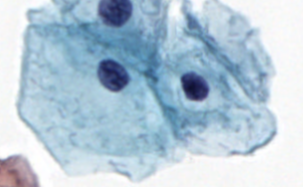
Cervical cytology, Papanicolaou stain.
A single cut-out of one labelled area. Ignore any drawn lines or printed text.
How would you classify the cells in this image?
The finding here is intermediate squamous cell(s).